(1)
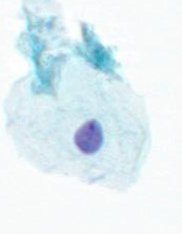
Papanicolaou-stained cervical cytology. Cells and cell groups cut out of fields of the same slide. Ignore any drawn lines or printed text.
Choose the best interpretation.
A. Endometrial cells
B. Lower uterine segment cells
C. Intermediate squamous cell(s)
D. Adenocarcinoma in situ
C. Intermediate squamous cell(s)
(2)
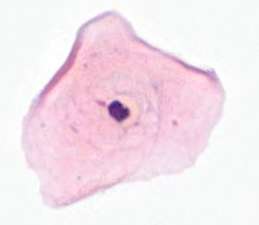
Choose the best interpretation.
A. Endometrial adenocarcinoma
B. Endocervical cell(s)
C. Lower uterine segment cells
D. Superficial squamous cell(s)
D. Superficial squamous cell(s)
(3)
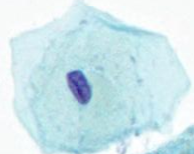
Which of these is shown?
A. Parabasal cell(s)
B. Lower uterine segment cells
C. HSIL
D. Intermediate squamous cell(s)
D. Intermediate squamous cell(s)